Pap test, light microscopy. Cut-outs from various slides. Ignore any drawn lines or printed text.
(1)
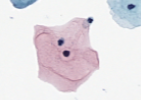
{"finding": "superficial squamous cell(s)", "category": "normal cellular component"}
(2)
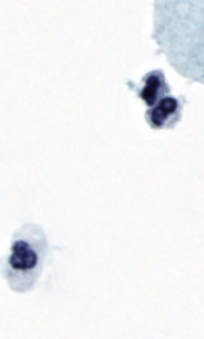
{"finding": "neutrophil(s)"}
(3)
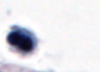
{"finding": "neutrophil(s)"}
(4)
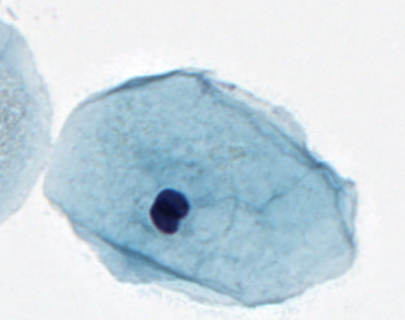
{"finding": "intermediate squamous cell(s)", "category": "normal cellular component"}